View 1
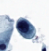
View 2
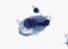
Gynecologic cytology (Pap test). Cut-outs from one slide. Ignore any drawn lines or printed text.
View 1: HSIL
View 2: low-grade squamous intraepithelial lesion (LSIL)